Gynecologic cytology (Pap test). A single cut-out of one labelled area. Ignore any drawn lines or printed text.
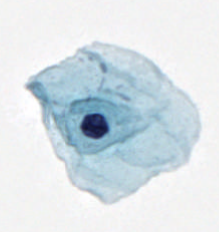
This shows intermediate squamous cell(s).